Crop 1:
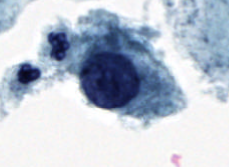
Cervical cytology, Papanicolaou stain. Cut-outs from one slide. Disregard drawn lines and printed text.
This shows low-grade squamous intraepithelial lesion (LSIL).
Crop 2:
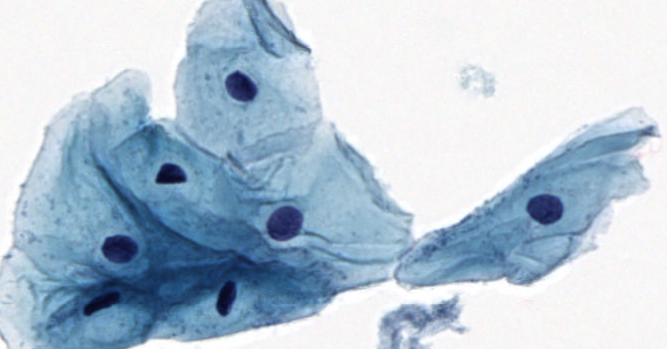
Seen here: intermediate squamous cell(s) (category: normal cellular component).
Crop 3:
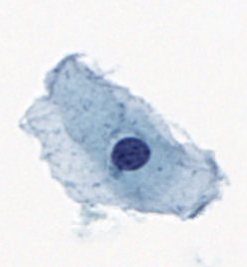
Intermediate squamous cell(s). Category: normal cellular component.
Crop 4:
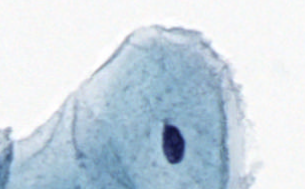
Interpretation: intermediate squamous cell(s).
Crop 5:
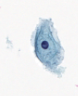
Intermediate squamous cell(s). Category: normal cellular component.